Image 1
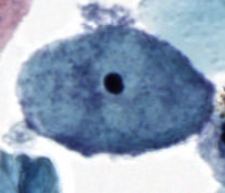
Gynecologic cytology (Pap test).
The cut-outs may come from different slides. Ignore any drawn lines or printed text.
Gardnerella vaginalis. Category: organism.
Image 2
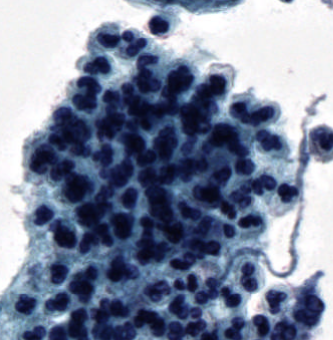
The finding here is polymorphonuclear neutrophil(s).
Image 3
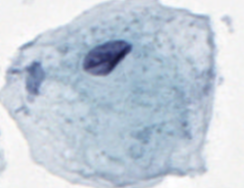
Read as intermediate squamous cell(s).
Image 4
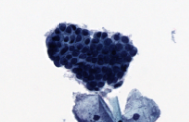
Endocervical glandular cell(s).
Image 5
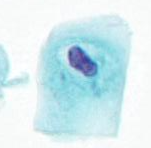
Intermediate squamous cell(s). Category: normal cellular component.
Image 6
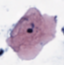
Superficial squamous cell(s).